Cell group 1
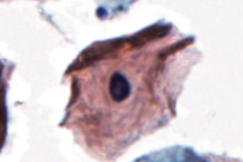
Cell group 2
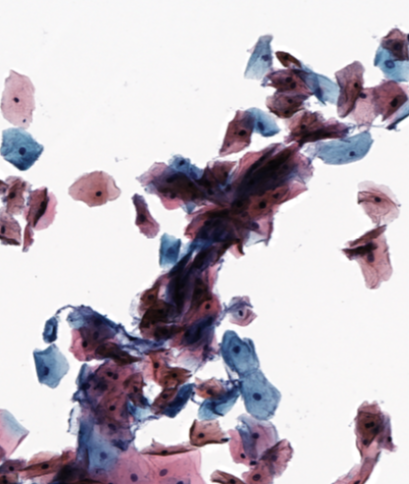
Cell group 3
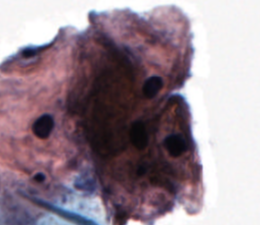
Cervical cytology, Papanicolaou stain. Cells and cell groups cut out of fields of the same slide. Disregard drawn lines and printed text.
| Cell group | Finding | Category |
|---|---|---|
| 1 | superficial squamous cell(s) | normal cellular component |
| 2 | fungal organisms morphologically consistent with Candida spp. | organism |
| 3 | superficial squamous cell(s) | normal cellular component |